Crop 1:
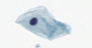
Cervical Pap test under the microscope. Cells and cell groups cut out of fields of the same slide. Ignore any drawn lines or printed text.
{"finding": "intermediate squamous cell(s)", "category": "normal cellular component"}
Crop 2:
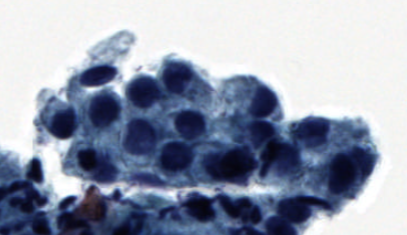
{"finding": "parabasal cell(s)", "category": "normal cellular component"}
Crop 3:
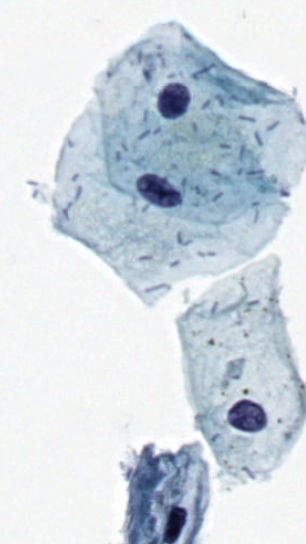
{"finding": "intermediate squamous cell(s)", "category": "normal cellular component"}
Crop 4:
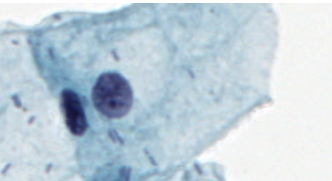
{"finding": "intermediate squamous cell(s)", "category": "normal cellular component"}